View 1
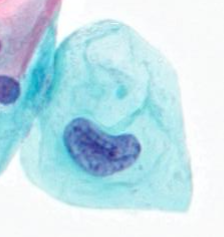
Pap test, light microscopy.
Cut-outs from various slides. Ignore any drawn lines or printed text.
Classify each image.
Read as low-grade squamous intraepithelial lesion (LSIL).
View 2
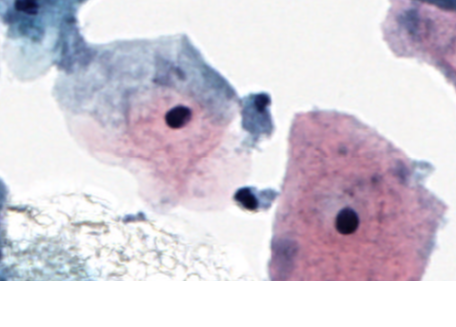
Seen here: shift in flora suggestive of bacterial vaginosis (category: organism).
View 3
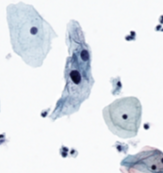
This shows low-grade squamous intraepithelial lesion (LSIL).
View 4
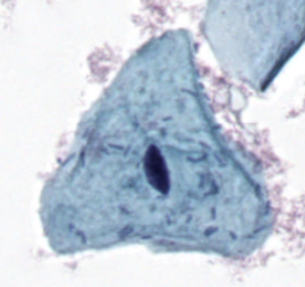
Seen here: intermediate squamous cell(s) (category: normal cellular component).